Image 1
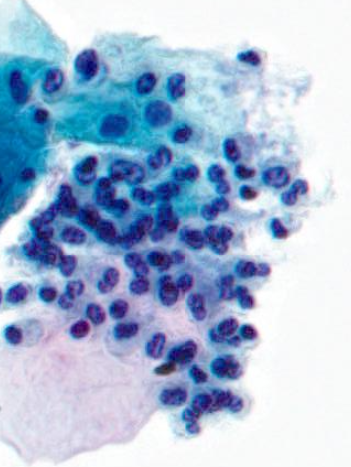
Cervical Pap test under the microscope.
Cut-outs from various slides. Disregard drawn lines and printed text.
Finding: neutrophil(s)
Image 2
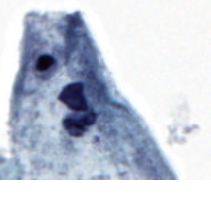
Finding: intermediate squamous cell(s)
Category: normal cellular component
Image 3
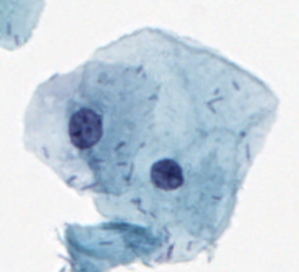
Finding: intermediate squamous cell(s)
Category: normal cellular component
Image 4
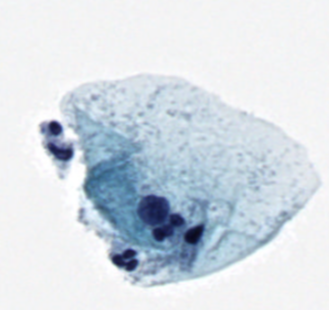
Finding: intermediate squamous cell(s)
Category: normal cellular component
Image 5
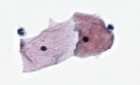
Finding: superficial squamous cell(s)
Category: normal cellular component